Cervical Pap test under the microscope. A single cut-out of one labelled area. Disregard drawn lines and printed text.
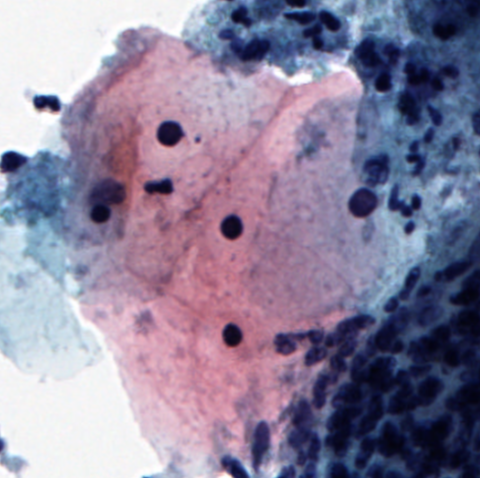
{"finding": "superficial squamous cell(s)", "category": "normal cellular component"}